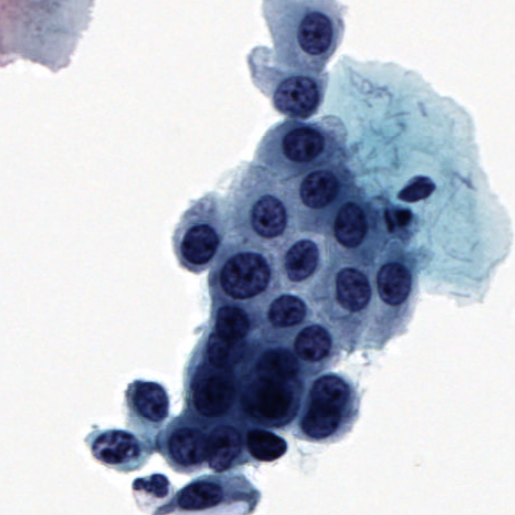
Papanicolaou-stained cervical cytology.
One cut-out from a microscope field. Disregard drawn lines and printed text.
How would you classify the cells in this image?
Read as squamous cell(s) with repair.